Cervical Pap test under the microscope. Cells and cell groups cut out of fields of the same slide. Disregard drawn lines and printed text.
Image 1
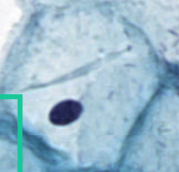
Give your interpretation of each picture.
Superficial squamous cell(s). Category: normal cellular component.
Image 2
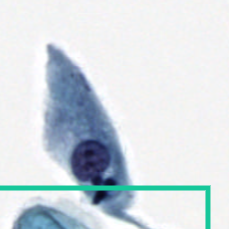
Squamous metaplasia.
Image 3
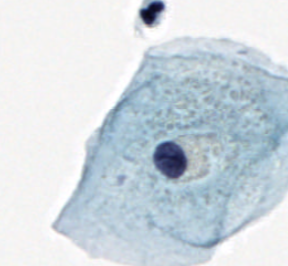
This shows intermediate squamous cell(s).
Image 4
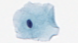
Read as intermediate squamous cell(s).